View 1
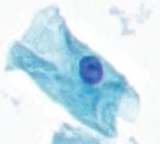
Cervical cytology, Papanicolaou stain.
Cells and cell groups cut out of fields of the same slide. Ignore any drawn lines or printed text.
Intermediate squamous cell(s). Category: normal cellular component.
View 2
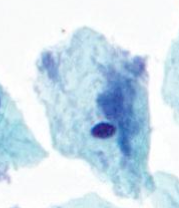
The finding here is Gardnerella vaginalis.